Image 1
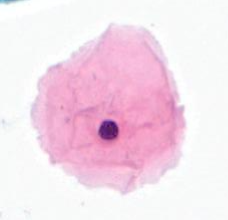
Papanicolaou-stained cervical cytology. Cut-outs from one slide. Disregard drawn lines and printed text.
Superficial squamous cell(s). Category: normal cellular component.
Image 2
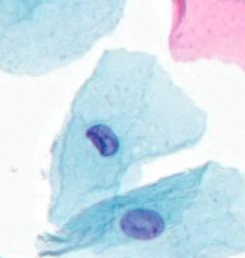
Interpretation: superficial squamous cell(s).
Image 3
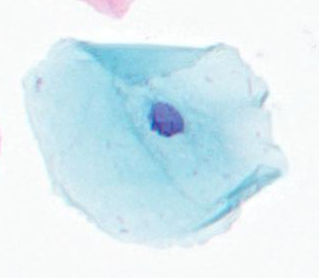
Read as intermediate squamous cell(s).
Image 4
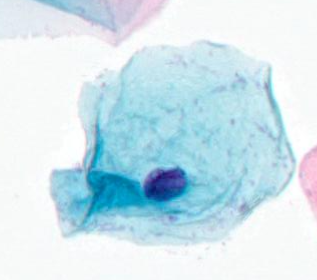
Read as intermediate squamous cell(s).
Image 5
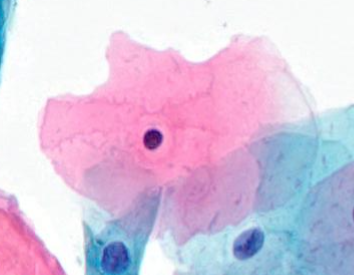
Superficial squamous cell(s). Category: normal cellular component.
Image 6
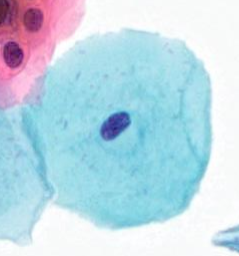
Intermediate squamous cell(s).